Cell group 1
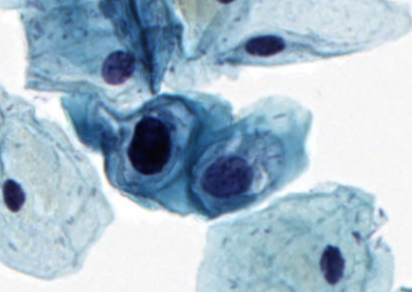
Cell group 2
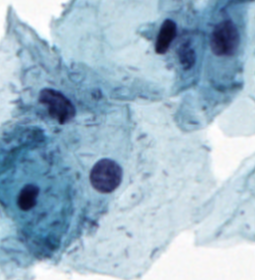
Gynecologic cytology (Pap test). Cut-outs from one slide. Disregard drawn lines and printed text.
Cell group 1: LSIL
Cell group 2: intermediate squamous cell(s)